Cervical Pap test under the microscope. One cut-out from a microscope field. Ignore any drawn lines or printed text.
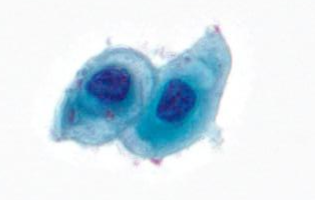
Finding: ASC-H
Category: epithelial cell abnormality, squamous